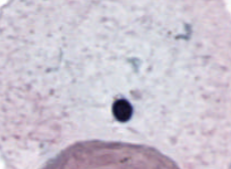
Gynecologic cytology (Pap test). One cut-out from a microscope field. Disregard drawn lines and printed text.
{"finding": "superficial squamous cell(s)", "category": "normal cellular component"}